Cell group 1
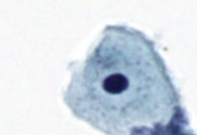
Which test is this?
Papanicolaou-stained cervical cytology.
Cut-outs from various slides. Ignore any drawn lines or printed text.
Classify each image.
Interpretation: intermediate squamous cell(s).
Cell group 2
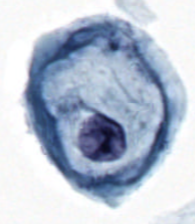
Interpretation: low-grade squamous intraepithelial lesion (LSIL).
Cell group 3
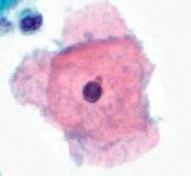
This shows superficial squamous cell(s).
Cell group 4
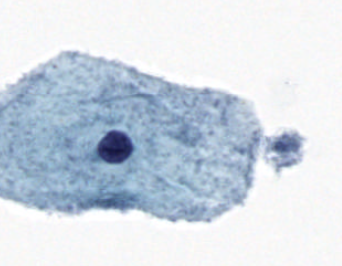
The finding here is Gardnerella vaginalis.
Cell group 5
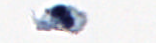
Interpretation: neutrophil(s).
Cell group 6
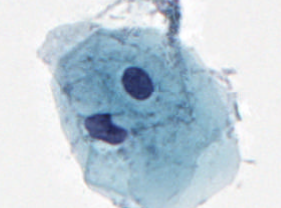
Interpretation: intermediate squamous cell(s).
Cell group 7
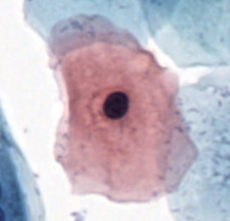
Interpretation: superficial squamous cell(s).
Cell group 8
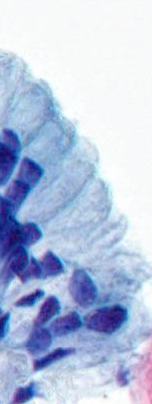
Endocervical glandular cell(s).